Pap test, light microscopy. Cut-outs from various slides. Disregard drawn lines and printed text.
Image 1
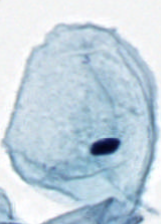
{"finding": "superficial squamous cell(s)", "category": "normal cellular component"}
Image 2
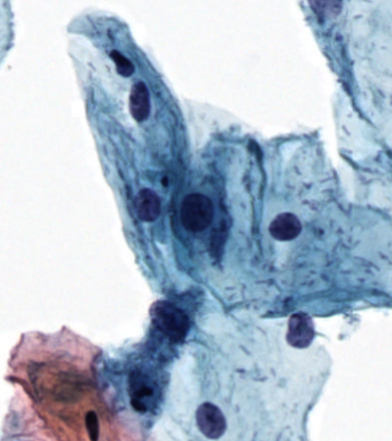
{"finding": "intermediate squamous cell(s)", "category": "normal cellular component"}
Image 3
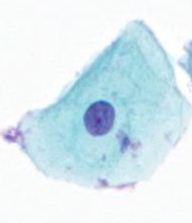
{"finding": "intermediate squamous cell(s)", "category": "normal cellular component"}
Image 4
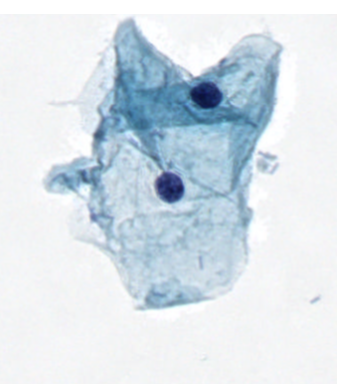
{"finding": "intermediate squamous cell(s)", "category": "normal cellular component"}
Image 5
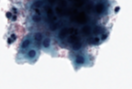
{"finding": "parabasal cell(s)", "category": "normal cellular component"}
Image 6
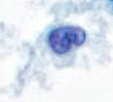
{"finding": "histiocyte(s)"}